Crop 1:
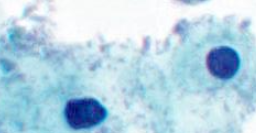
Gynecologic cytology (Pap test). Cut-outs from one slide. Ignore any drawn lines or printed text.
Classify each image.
Read as low-grade squamous intraepithelial lesion (LSIL).
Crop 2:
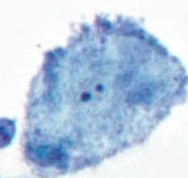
Seen here: shift in flora suggestive of bacterial vaginosis (category: organism).
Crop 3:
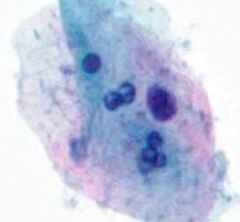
Seen here: shift in flora suggestive of bacterial vaginosis (category: organism).
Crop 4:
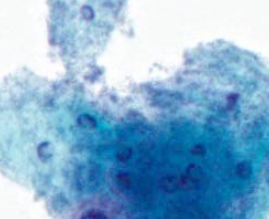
The finding here is shift in flora suggestive of bacterial vaginosis.
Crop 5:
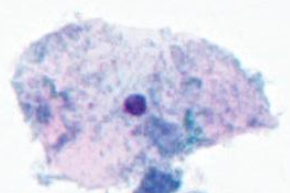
Interpretation: shift in flora suggestive of bacterial vaginosis.
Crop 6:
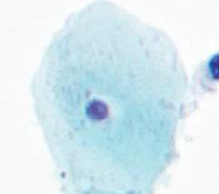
Interpretation: superficial squamous cell(s).